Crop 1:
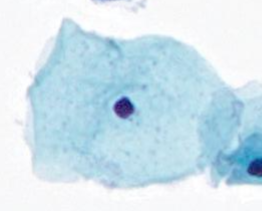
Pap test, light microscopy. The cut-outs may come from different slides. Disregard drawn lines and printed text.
Seen here: superficial squamous cell(s) (category: normal cellular component).
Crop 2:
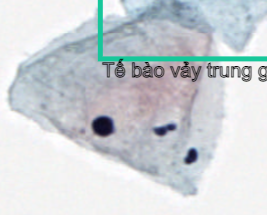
Superficial squamous cell(s). Category: normal cellular component.
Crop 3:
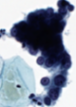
Seen here: ASC-H (category: epithelial cell abnormality, squamous).
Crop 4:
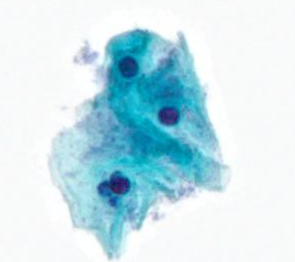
This shows Gardnerella vaginalis (shift in flora suggestive of bacterial vaginosis).
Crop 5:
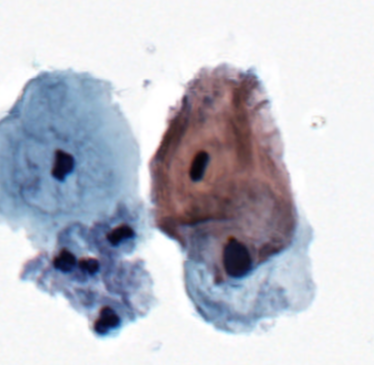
The finding here is Gardnerella vaginalis (shift in flora suggestive of bacterial vaginosis).
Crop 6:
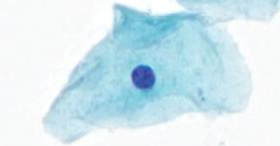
Read as intermediate squamous cell(s).